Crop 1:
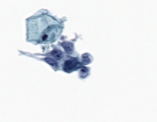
Cervical Pap test under the microscope.
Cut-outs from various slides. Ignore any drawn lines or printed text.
Seen here: atypical glandular cells, favor neoplastic (AGC-FN) (category: epithelial cell abnormality, glandular).
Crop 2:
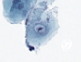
This shows squamous cell(s) with a perinuclear halo.
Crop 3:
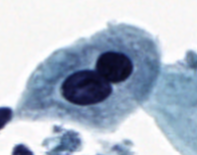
This shows atypical squamous cells, cannot exclude HSIL (ASC-H).